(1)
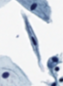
Gynecologic cytology (Pap test).
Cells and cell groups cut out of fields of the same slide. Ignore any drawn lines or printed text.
Squamous metaplasia.
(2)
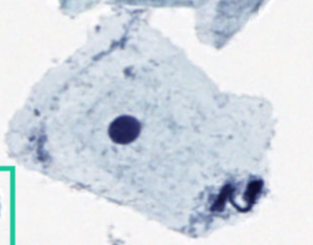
Interpretation: superficial squamous cell(s).
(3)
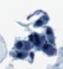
Read as endocervical glandular cell(s).
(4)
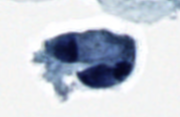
Endocervical glandular cell(s).
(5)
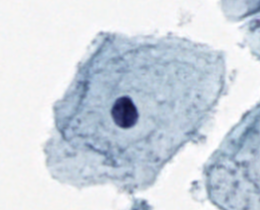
Seen here: superficial squamous cell(s) (category: normal cellular component).
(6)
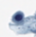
Parabasal cell(s). Category: normal cellular component.